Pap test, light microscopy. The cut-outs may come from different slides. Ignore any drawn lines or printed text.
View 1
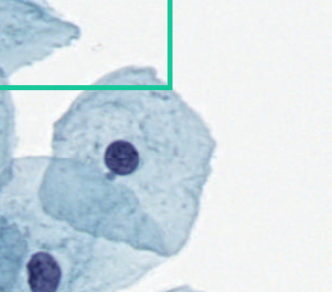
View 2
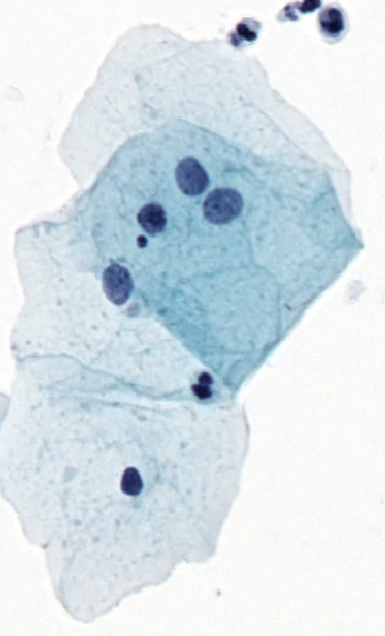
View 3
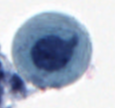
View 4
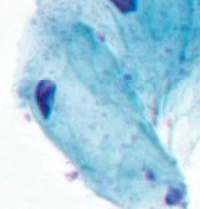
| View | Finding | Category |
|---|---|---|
| 1 | intermediate squamous cell(s) | normal cellular component |
| 2 | intermediate squamous cell(s) | normal cellular component |
| 3 | parabasal cell(s) | normal cellular component |
| 4 | superficial squamous cell(s) | normal cellular component |